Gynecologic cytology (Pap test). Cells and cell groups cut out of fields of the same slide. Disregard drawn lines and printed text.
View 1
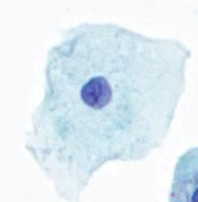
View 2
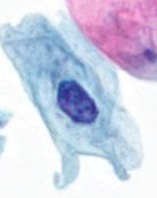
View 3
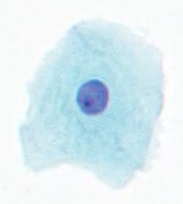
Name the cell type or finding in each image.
View 1: intermediate squamous cell(s)
View 2: low-grade squamous intraepithelial lesion (LSIL)
View 3: intermediate squamous cell(s)